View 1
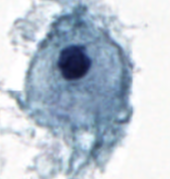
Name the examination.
Pap test, light microscopy.
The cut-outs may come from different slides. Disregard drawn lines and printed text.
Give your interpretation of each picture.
Read as intermediate squamous cell(s).
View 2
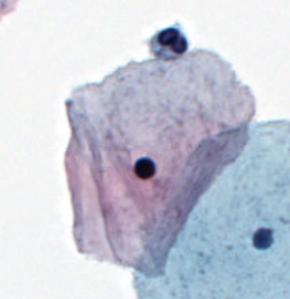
Superficial squamous cell(s).
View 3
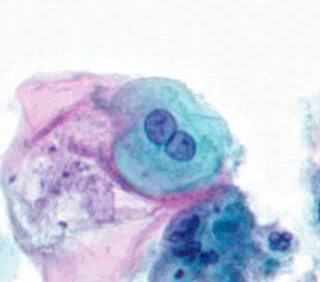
Read as atypical squamous cells of undetermined significance (ASC-US).
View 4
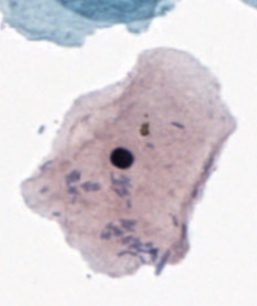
Superficial squamous cell(s).
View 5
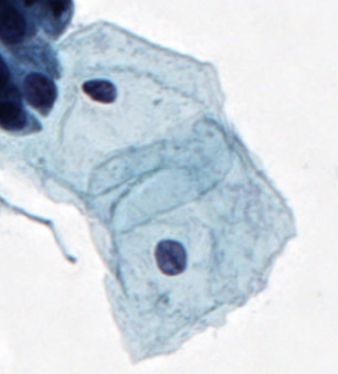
Seen here: intermediate squamous cell(s) (category: normal cellular component).
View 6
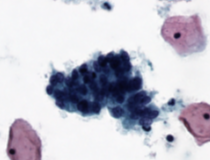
Interpretation: atypical endocervical cells, NOS.